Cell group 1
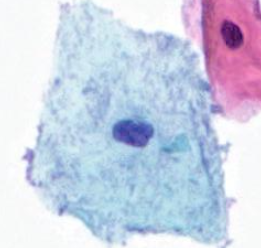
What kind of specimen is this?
Papanicolaou-stained cervical cytology.
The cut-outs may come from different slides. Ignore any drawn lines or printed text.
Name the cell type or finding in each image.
The finding here is shift in flora suggestive of bacterial vaginosis.
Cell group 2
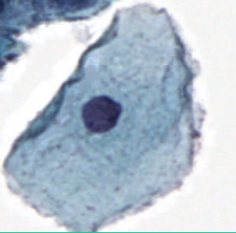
Interpretation: intermediate squamous cell(s).
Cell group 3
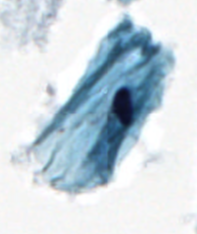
Superficial squamous cell(s). Category: normal cellular component.
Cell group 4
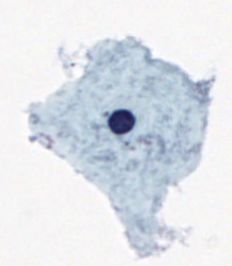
Interpretation: superficial squamous cell(s).
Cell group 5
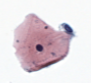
Interpretation: superficial squamous cell(s).
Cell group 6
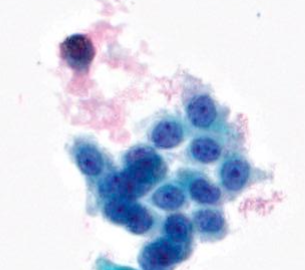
High-grade squamous intraepithelial lesion (HSIL).